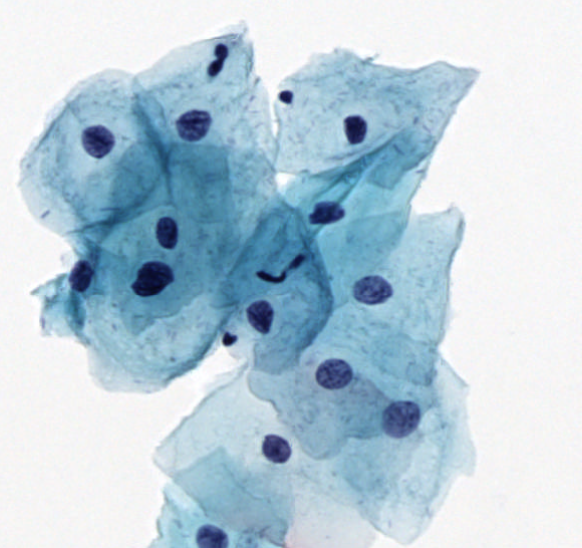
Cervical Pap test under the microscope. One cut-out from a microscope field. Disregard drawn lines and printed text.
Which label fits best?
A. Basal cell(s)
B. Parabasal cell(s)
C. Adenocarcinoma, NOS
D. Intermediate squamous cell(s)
D. Intermediate squamous cell(s)